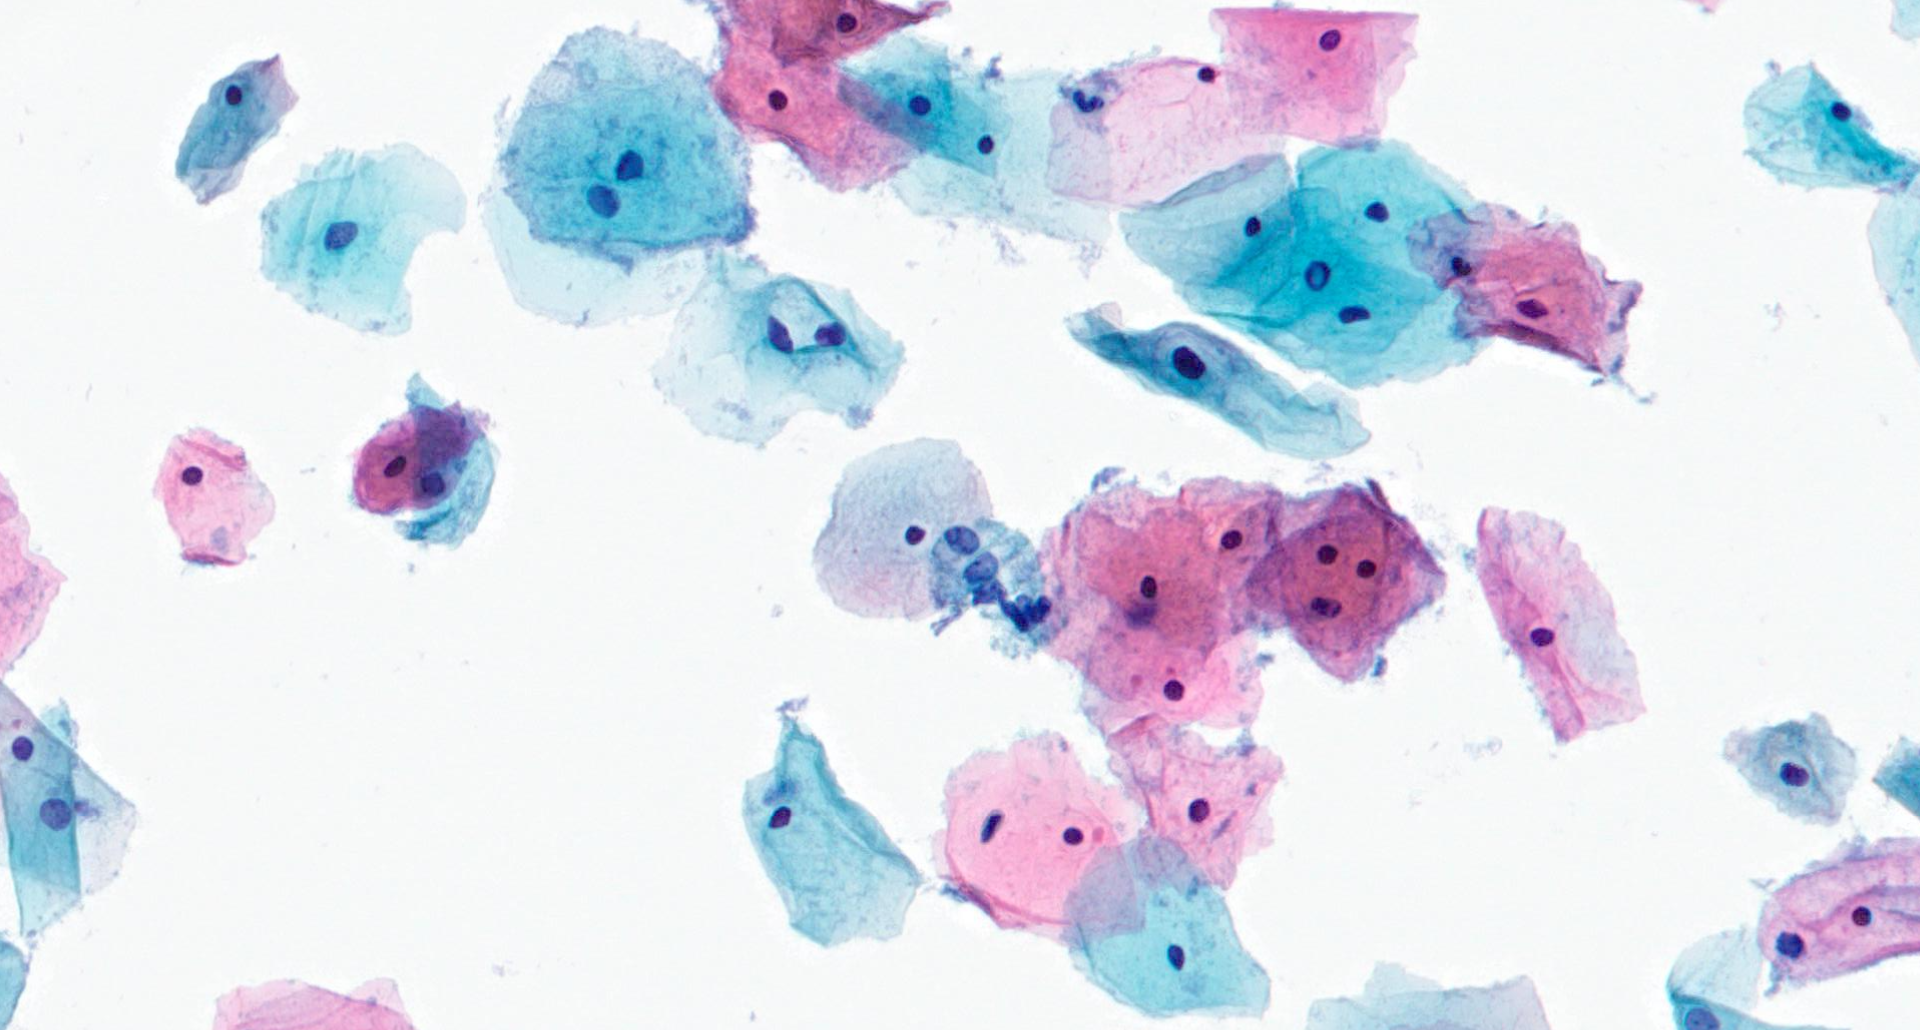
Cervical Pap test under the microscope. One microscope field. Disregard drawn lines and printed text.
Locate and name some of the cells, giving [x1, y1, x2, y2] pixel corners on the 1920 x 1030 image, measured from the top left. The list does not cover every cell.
1. Superficial squamous cell(s): [142, 415, 291, 584]
2. Superficial squamous cell(s): [146, 31, 302, 209]
3. Intermediate squamous cell(s): [250, 117, 476, 345]
4. Superficial squamous cell(s): [336, 360, 510, 575]
5. Superficial squamous cell(s): [458, 4, 925, 453]
6. Superficial squamous cell(s): [713, 697, 934, 963]
7. Endocervical glandular cell(s): [916, 505, 1083, 640]
8. Superficial squamous cell(s): [925, 701, 1293, 1028]
9. Intermediate squamous cell(s): [1060, 112, 1514, 476]
10. Superficial squamous cell(s): [1464, 496, 1660, 753]
11. Superficial squamous cell(s): [1701, 679, 1866, 834]
12. Superficial squamous cell(s): [1715, 36, 1920, 207]